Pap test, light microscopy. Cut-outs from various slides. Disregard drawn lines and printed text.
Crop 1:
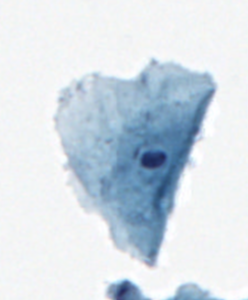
Read as superficial squamous cell(s).
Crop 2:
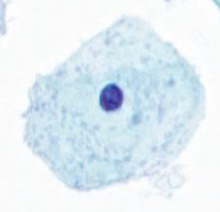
This shows intermediate squamous cell(s).
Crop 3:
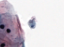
Interpretation: Trichomonas vaginalis.
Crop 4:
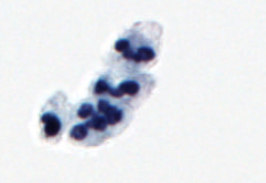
Interpretation: neutrophil(s).
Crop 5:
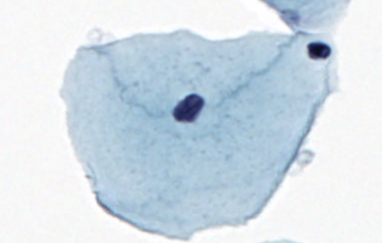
The finding here is intermediate squamous cell(s).